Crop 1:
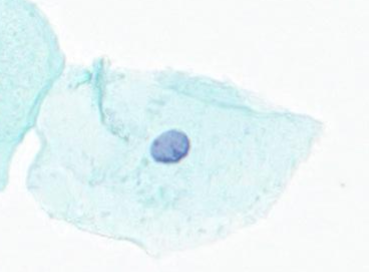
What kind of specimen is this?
Pap test, light microscopy.
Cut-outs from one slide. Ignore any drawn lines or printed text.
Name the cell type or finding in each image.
Interpretation: intermediate squamous cell(s).
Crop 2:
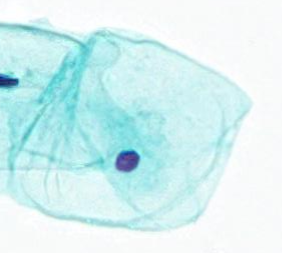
Read as superficial squamous cell(s).
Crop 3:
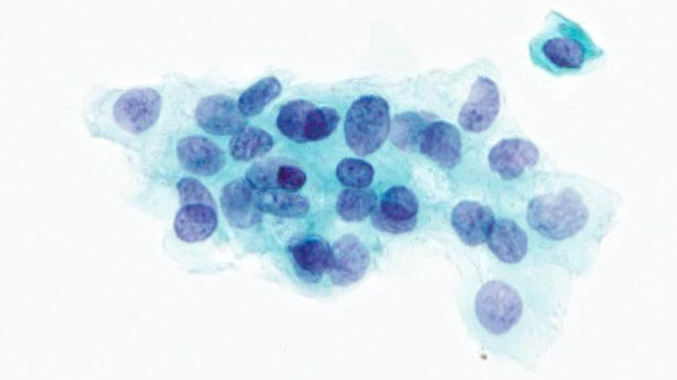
ASC-H.
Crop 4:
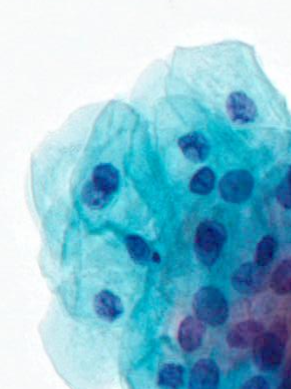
Intermediate squamous cell(s).
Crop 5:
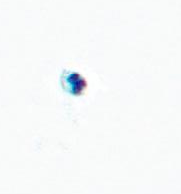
Read as polymorphonuclear neutrophil(s).